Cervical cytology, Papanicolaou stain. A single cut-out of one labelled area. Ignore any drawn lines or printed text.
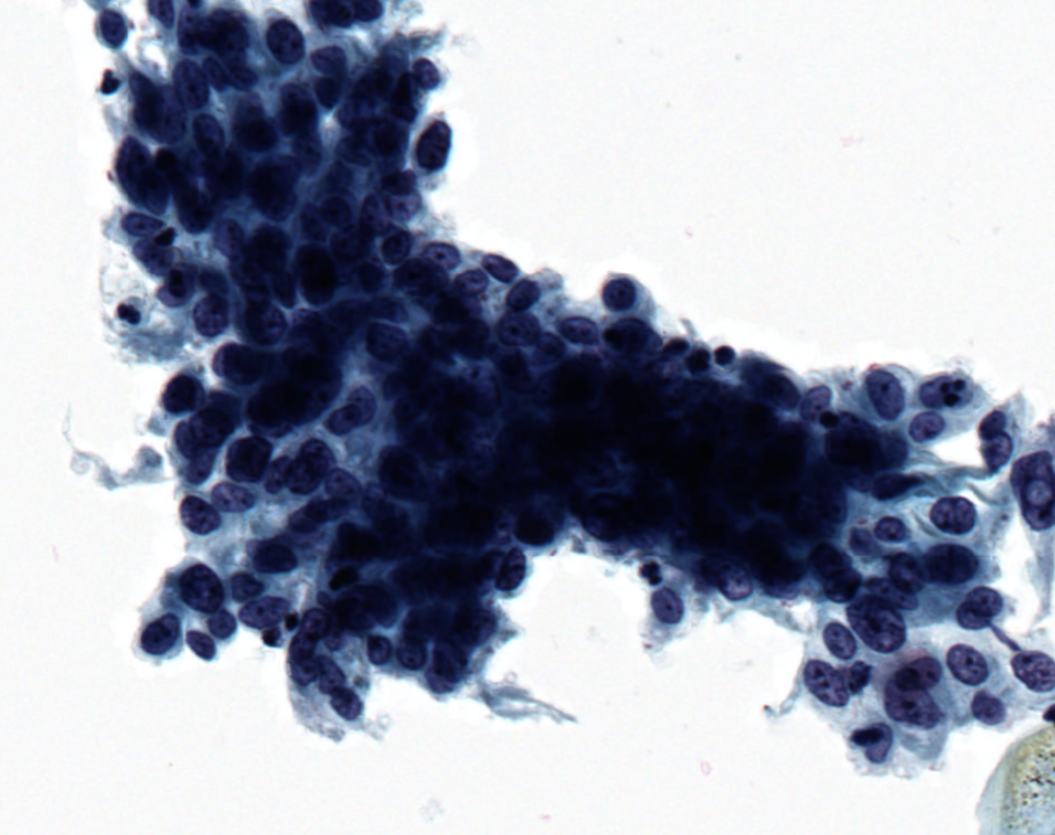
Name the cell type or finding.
Seen here: high-grade squamous intraepithelial lesion (HSIL) (category: epithelial cell abnormality, squamous).